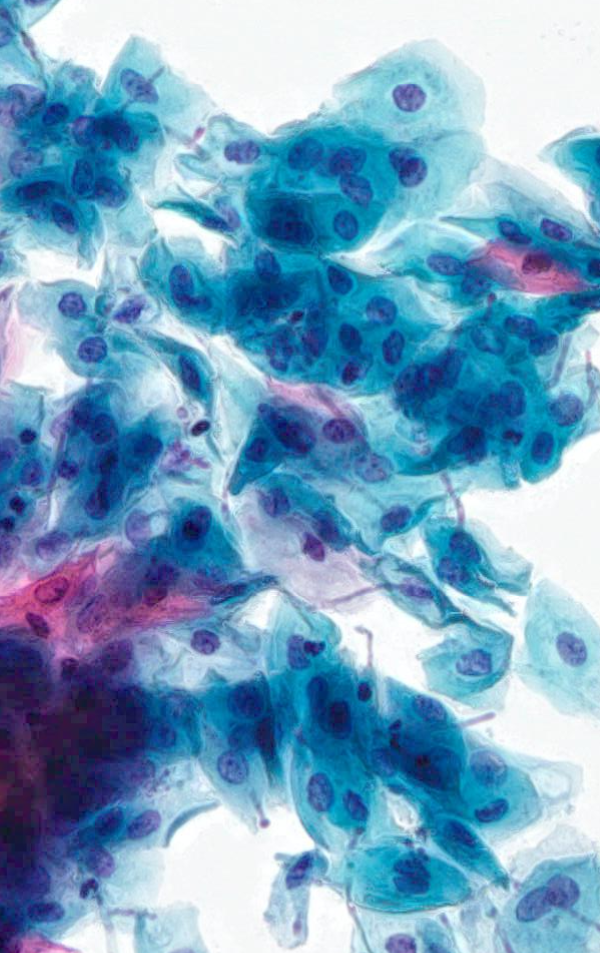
Papanicolaou-stained cervical cytology.
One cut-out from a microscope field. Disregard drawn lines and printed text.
Finding: Candida spp.
Category: organism